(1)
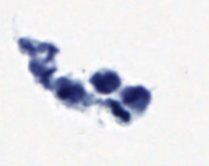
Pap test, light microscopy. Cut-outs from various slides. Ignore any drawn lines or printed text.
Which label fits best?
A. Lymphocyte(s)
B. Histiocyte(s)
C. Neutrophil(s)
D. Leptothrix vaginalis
C. Neutrophil(s)
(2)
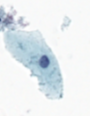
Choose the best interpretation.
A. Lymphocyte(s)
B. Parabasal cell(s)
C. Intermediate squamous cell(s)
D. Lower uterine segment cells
C. Intermediate squamous cell(s)